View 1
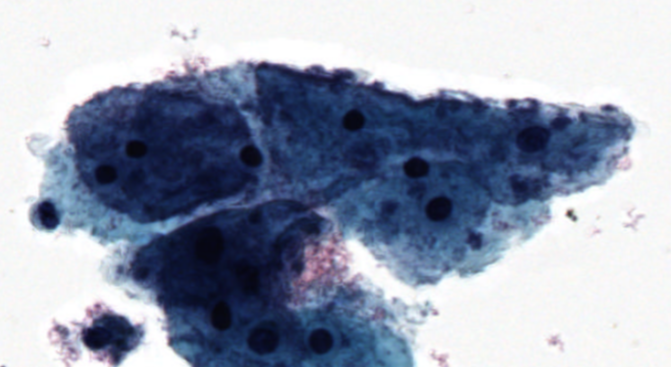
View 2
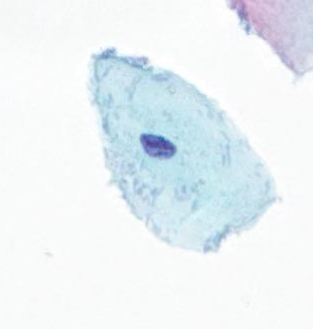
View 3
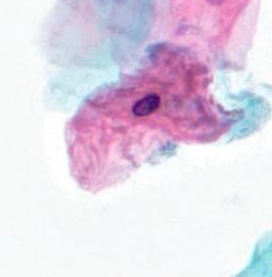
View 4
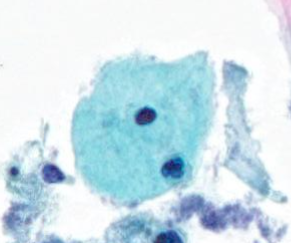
Cervical cytology, Papanicolaou stain.
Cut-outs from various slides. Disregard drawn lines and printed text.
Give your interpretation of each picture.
View 1: shift in flora suggestive of bacterial vaginosis
View 2: intermediate squamous cell(s)
View 3: superficial squamous cell(s)
View 4: superficial squamous cell(s)